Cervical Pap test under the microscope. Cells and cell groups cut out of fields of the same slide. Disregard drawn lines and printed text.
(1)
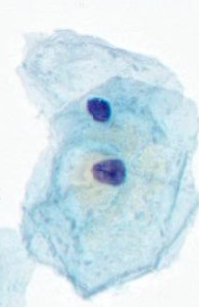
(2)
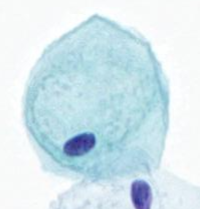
Image 1: intermediate squamous cell(s)
Image 2: superficial squamous cell(s)